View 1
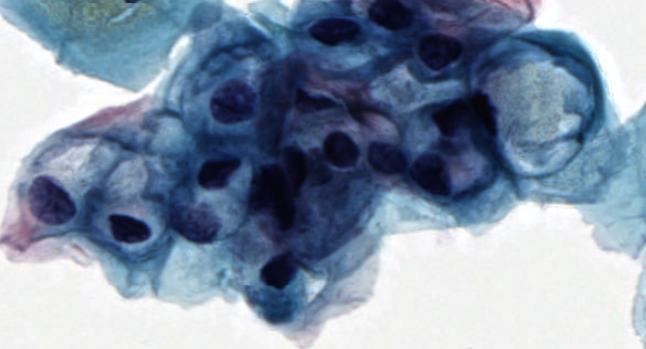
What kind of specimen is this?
Pap test, light microscopy.
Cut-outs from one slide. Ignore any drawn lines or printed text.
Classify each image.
This shows low-grade squamous intraepithelial lesion (LSIL).
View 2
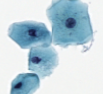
Interpretation: intermediate squamous cell(s).
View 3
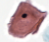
Read as superficial squamous cell(s).
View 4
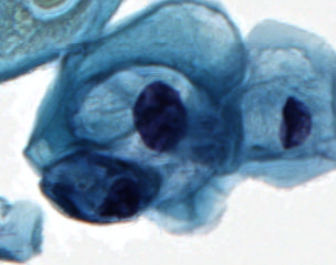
This shows low-grade squamous intraepithelial lesion (LSIL).
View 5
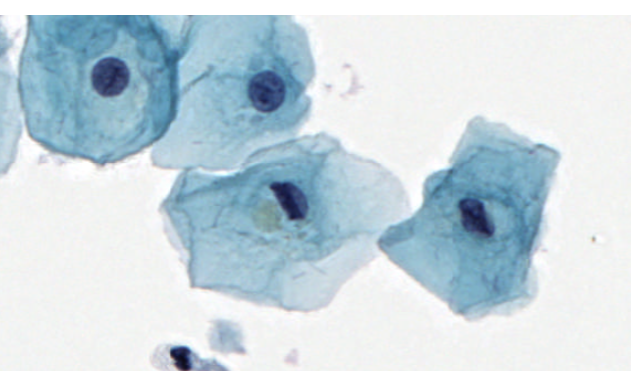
Seen here: intermediate squamous cell(s) (category: normal cellular component).